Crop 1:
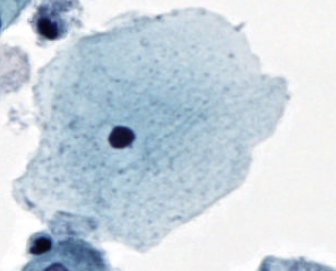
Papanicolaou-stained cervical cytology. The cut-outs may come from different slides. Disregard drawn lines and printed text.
Finding: superficial squamous cell(s)
Category: normal cellular component
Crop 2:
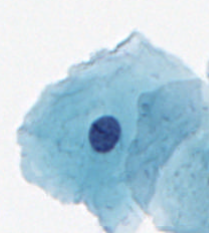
Finding: intermediate squamous cell(s)
Category: normal cellular component
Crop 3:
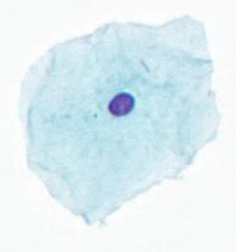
Finding: superficial squamous cell(s)
Category: normal cellular component
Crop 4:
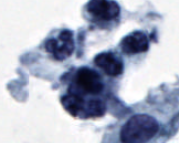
Finding: polymorphonuclear neutrophil(s)
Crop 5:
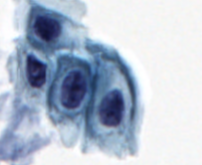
Finding: atypical squamous cells, cannot exclude HSIL (ASC-H)
Category: epithelial cell abnormality, squamous